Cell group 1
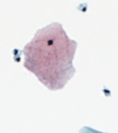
Gynecologic cytology (Pap test).
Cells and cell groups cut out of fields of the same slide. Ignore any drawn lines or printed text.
{"finding": "superficial squamous cell(s)", "category": "normal cellular component"}
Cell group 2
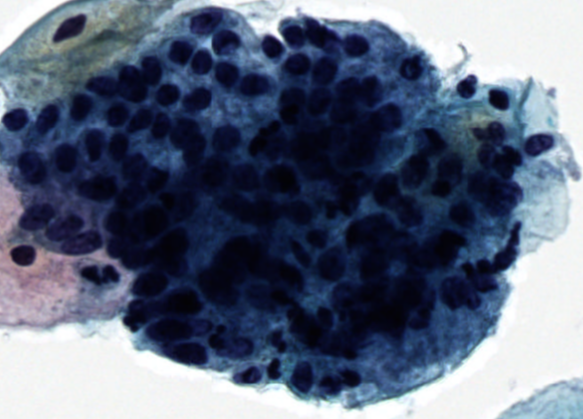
{"finding": "endocervical cell(s)", "category": "normal cellular component"}
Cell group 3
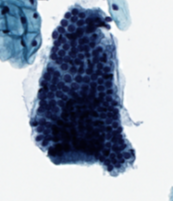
{"finding": "endocervical cell(s)", "category": "normal cellular component"}
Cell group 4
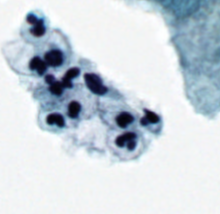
{"finding": "neutrophil(s)"}
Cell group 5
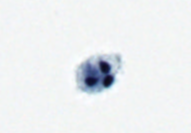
{"finding": "neutrophil(s)"}
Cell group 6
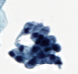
{"finding": "endocervical cell(s)", "category": "normal cellular component"}